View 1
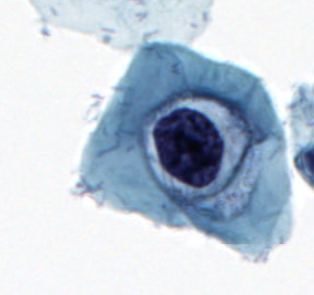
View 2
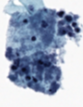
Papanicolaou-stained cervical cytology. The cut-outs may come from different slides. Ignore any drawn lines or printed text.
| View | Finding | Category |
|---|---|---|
| 1 | low-grade squamous intraepithelial lesion (LSIL) | epithelial cell abnormality, squamous |
| 2 | Gardnerella vaginalis | organism |